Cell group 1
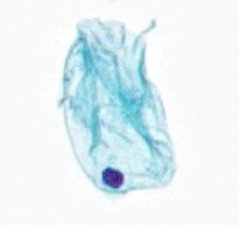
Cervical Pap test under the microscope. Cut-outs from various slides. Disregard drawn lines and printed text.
Superficial squamous cell(s).
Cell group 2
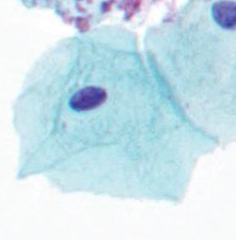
This shows superficial squamous cell(s).
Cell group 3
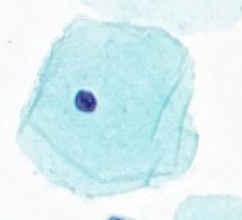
This shows superficial squamous cell(s).
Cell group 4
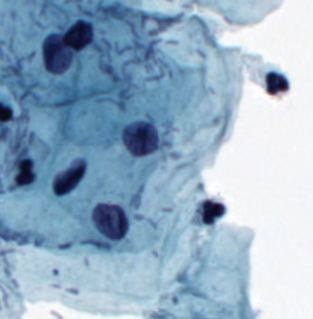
The finding here is intermediate squamous cell(s).
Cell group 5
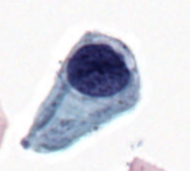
High-grade squamous intraepithelial lesion (HSIL). Category: epithelial cell abnormality, squamous.
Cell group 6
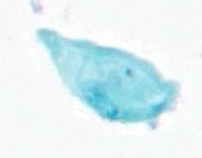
This shows superficial squamous cell(s).